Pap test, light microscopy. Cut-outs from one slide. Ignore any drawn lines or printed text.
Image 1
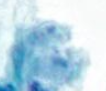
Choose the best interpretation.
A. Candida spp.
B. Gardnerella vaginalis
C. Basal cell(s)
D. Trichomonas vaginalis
D. Trichomonas vaginalis
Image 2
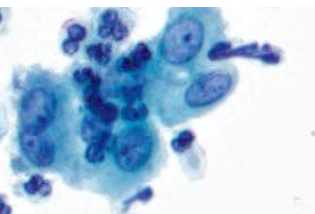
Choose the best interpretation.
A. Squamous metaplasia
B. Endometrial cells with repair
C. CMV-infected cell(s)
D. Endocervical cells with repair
A. Squamous metaplasia
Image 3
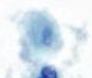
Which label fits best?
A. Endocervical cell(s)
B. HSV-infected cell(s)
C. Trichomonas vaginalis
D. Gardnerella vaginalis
C. Trichomonas vaginalis